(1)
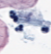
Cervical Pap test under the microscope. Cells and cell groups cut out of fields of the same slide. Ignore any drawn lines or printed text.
Finding: neutrophil(s)
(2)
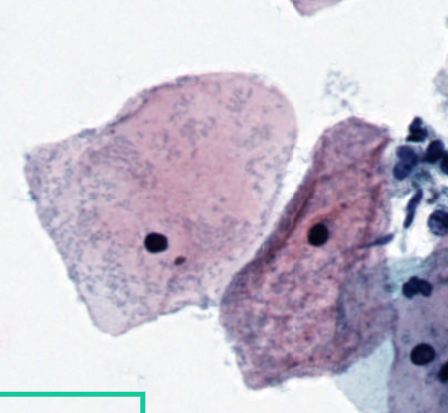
Finding: shift in flora suggestive of bacterial vaginosis
Category: organism
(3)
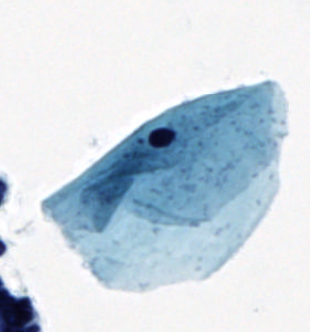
Finding: superficial squamous cell(s)
Category: normal cellular component
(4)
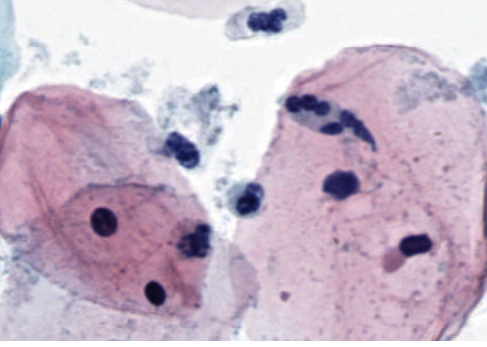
Finding: superficial squamous cell(s)
Category: normal cellular component
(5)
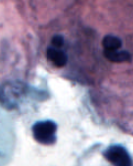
Finding: neutrophil(s)